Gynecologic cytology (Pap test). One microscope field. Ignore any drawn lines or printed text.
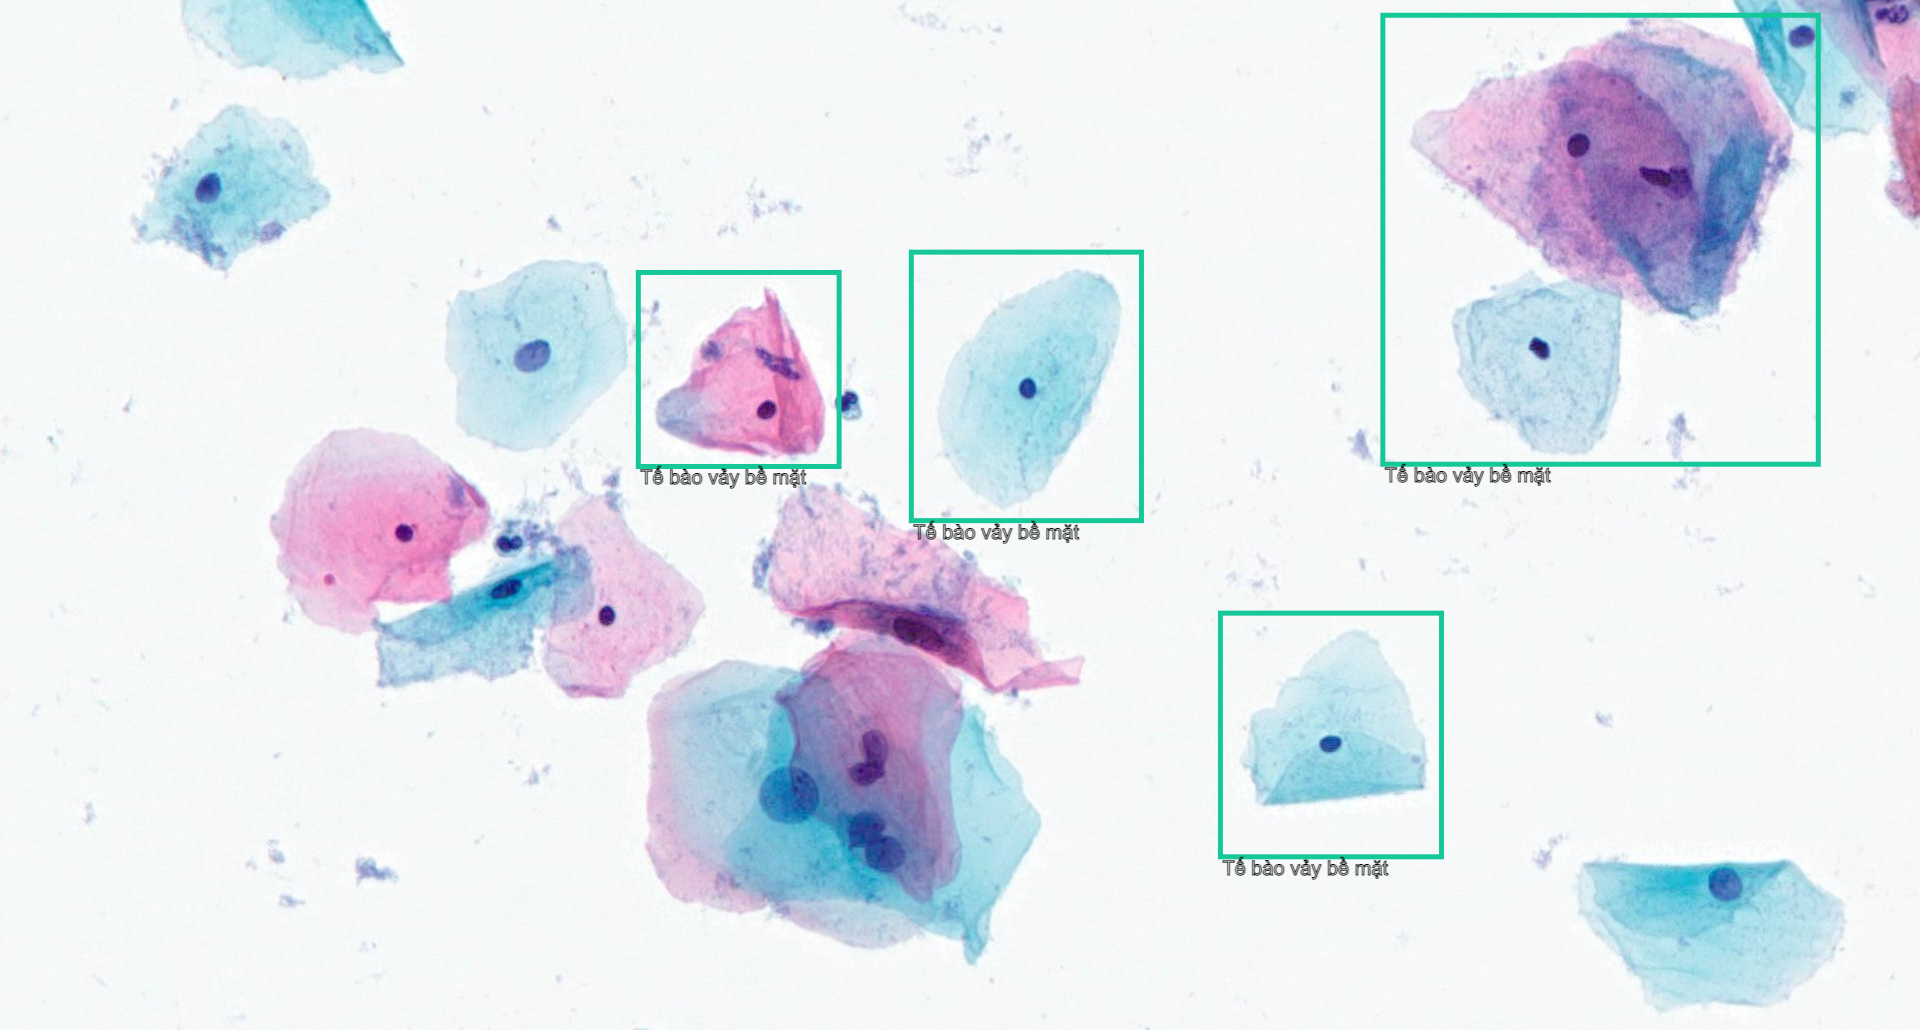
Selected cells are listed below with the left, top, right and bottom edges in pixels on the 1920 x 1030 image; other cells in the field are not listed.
- left=92, top=99, right=345, bottom=288: intermediate squamous cell(s)
- left=406, top=245, right=629, bottom=473: intermediate squamous cell(s)
- left=638, top=272, right=839, bottom=466: superficial squamous cell(s)
- left=911, top=252, right=1141, bottom=521: superficial squamous cell(s)
- left=1220, top=613, right=1442, bottom=857: superficial squamous cell(s)
- left=1383, top=15, right=1818, bottom=464: superficial squamous cell(s)